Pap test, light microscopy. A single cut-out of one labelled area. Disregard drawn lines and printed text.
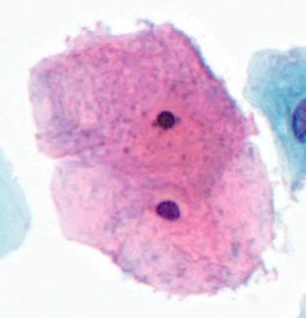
Superficial squamous cell(s). Category: normal cellular component.